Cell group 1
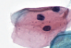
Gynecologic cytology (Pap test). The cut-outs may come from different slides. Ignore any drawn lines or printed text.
Seen here: superficial squamous cell(s) (category: normal cellular component).
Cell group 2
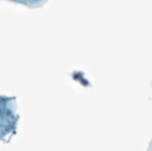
Trichomonas vaginalis. Category: organism.
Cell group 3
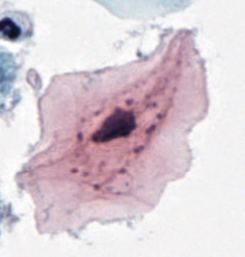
The finding here is superficial squamous cell(s).
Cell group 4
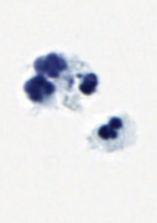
Neutrophil(s).
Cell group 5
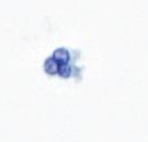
Interpretation: neutrophil(s).